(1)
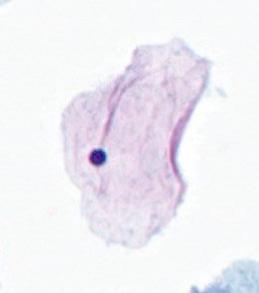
Pap test, light microscopy.
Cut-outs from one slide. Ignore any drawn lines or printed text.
{"finding": "superficial squamous cell(s)", "category": "normal cellular component"}
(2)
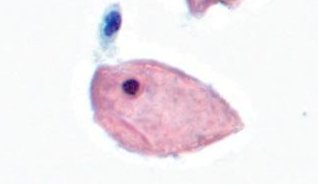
{"finding": "superficial squamous cell(s)", "category": "normal cellular component"}
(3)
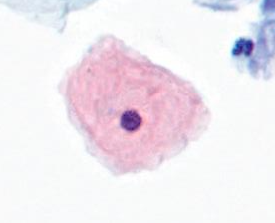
{"finding": "superficial squamous cell(s)", "category": "normal cellular component"}
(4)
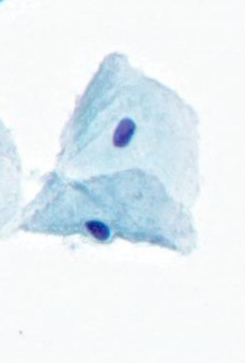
{"finding": "intermediate squamous cell(s)", "category": "normal cellular component"}
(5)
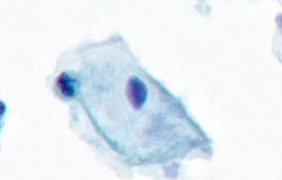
{"finding": "intermediate squamous cell(s)", "category": "normal cellular component"}
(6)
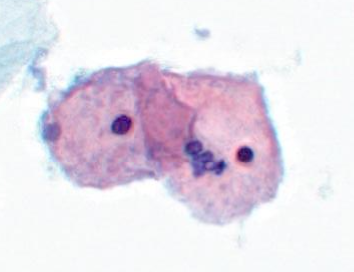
{"finding": "superficial squamous cell(s)", "category": "normal cellular component"}
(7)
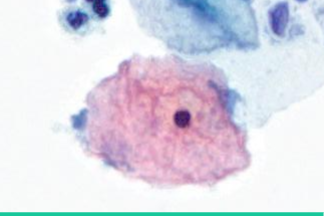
{"finding": "superficial squamous cell(s)", "category": "normal cellular component"}
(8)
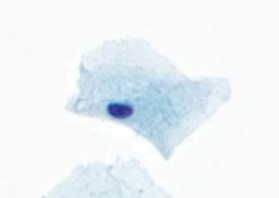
{"finding": "superficial squamous cell(s)", "category": "normal cellular component"}